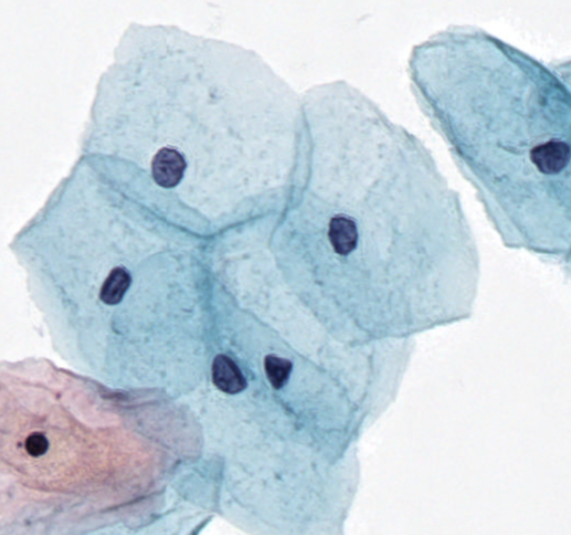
Cervical Pap test under the microscope.
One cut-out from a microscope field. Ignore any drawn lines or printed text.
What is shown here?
Seen here: intermediate squamous cell(s) (category: normal cellular component).